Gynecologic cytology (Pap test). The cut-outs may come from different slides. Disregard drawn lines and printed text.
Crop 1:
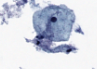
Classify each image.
This shows shift in flora suggestive of bacterial vaginosis.
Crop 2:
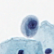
Parabasal cell(s).